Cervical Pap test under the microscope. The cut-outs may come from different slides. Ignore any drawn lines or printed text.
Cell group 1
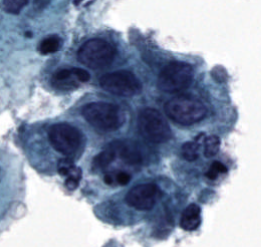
{"finding": "ASC-H", "category": "epithelial cell abnormality, squamous"}
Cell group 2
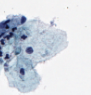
{"finding": "intermediate squamous cell(s)", "category": "normal cellular component"}
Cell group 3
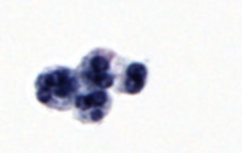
{"finding": "neutrophil(s)"}
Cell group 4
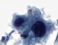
{"finding": "HSIL", "category": "epithelial cell abnormality, squamous"}
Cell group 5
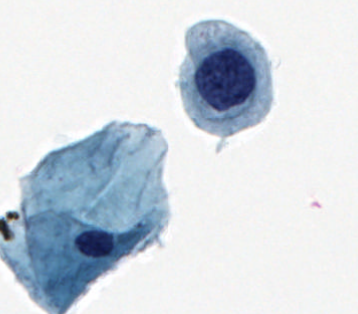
{"finding": "LSIL", "category": "epithelial cell abnormality, squamous"}
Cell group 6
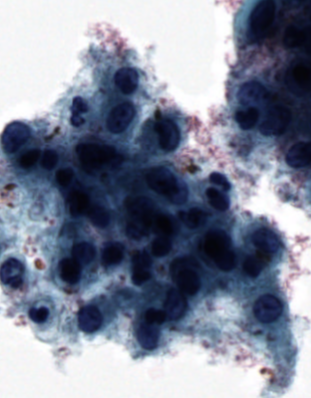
{"finding": "squamous metaplasia", "category": "non-neoplastic finding"}